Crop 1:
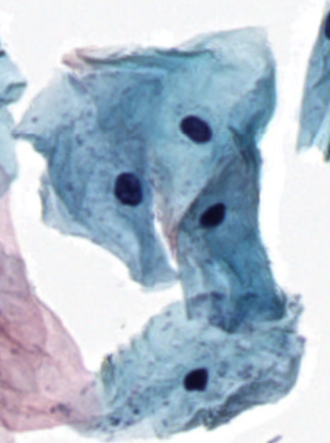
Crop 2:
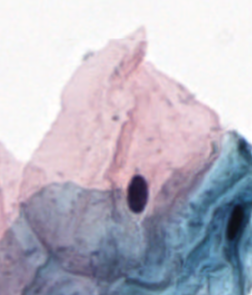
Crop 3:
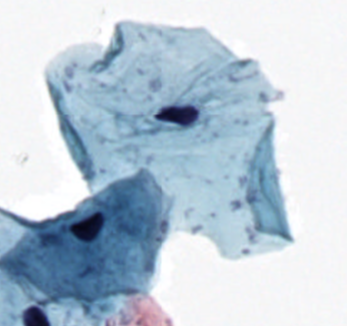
Cervical cytology, Papanicolaou stain.
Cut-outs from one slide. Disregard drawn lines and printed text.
{"crop_1": "intermediate squamous cell(s)", "crop_2": "superficial squamous cell(s)", "crop_3": "superficial squamous cell(s)"}